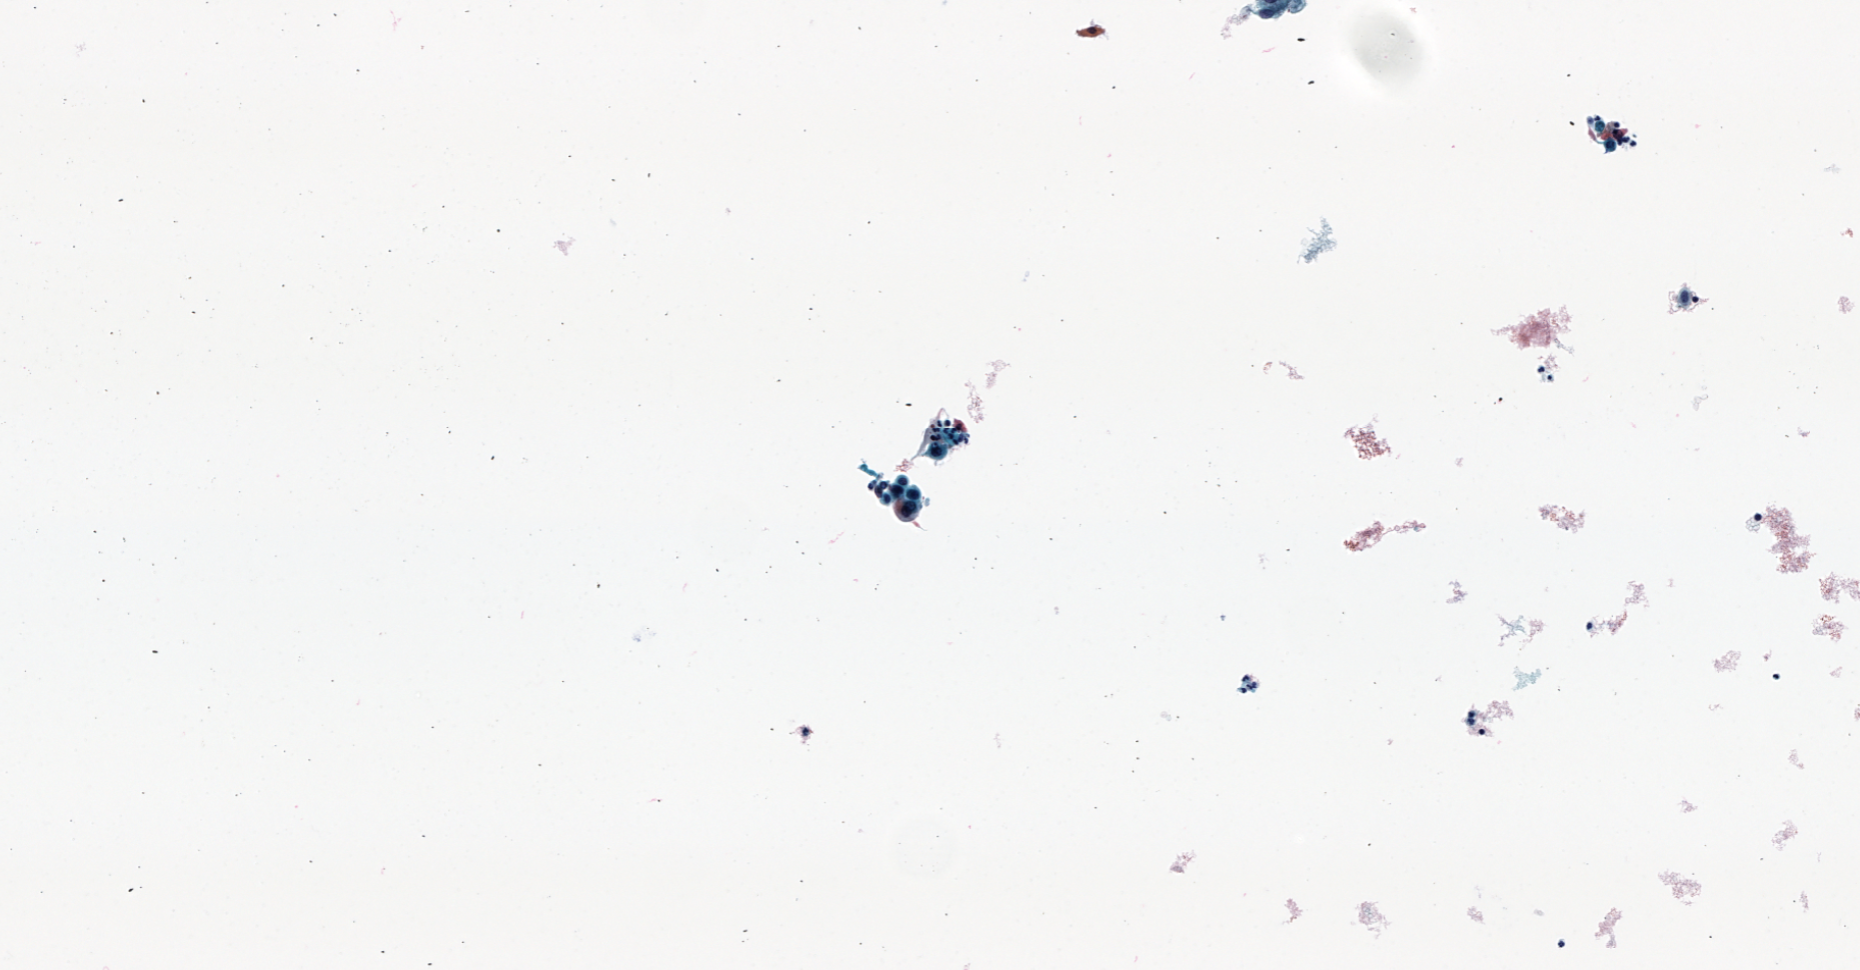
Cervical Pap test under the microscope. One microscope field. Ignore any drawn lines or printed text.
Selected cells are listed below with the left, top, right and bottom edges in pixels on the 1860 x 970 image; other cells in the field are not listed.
- left=891, top=378, right=1009, bottom=470: high-grade squamous intraepithelial lesion (HSIL)
- left=1440, top=695, right=1527, bottom=770: polymorphonuclear neutrophil(s)